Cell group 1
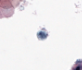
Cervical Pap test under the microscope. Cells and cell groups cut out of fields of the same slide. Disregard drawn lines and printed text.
Trichomonas vaginalis.
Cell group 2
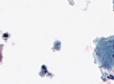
This shows Trichomonas vaginalis.
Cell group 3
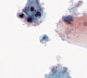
Interpretation: Trichomonas vaginalis.
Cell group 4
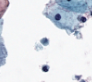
Trichomonas vaginalis.
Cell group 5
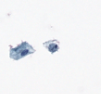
Trichomonas vaginalis.